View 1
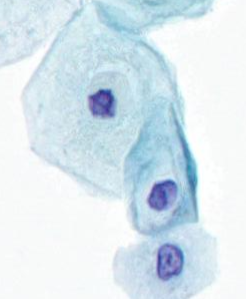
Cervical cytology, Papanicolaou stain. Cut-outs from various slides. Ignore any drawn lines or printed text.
{"finding": "intermediate squamous cell(s)", "category": "normal cellular component"}
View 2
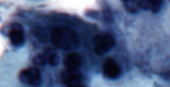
{"finding": "neutrophil(s)"}
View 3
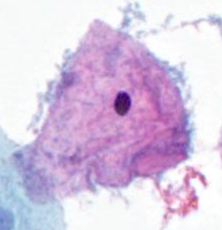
{"finding": "Gardnerella vaginalis", "category": "organism"}